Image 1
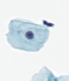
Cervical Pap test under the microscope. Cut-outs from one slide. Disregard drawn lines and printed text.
This shows intermediate squamous cell(s).
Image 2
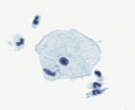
Seen here: intermediate squamous cell(s) (category: normal cellular component).
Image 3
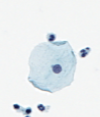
The finding here is intermediate squamous cell(s).
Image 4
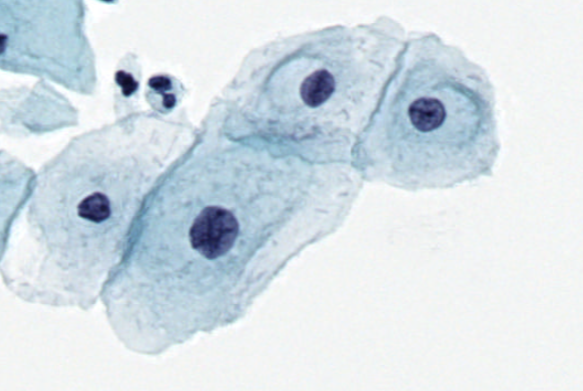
Interpretation: intermediate squamous cell(s).
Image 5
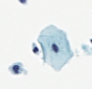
Intermediate squamous cell(s).
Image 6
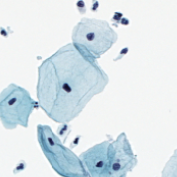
The finding here is intermediate squamous cell(s).
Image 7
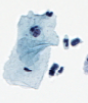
Interpretation: intermediate squamous cell(s).